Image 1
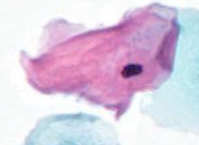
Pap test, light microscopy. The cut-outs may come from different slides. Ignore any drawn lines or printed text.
{"finding": "superficial squamous cell(s)", "category": "normal cellular component"}
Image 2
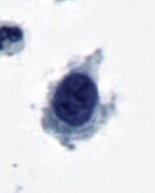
{"finding": "HSIL", "category": "epithelial cell abnormality, squamous"}
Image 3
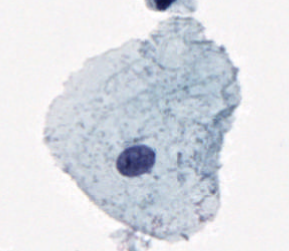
{"finding": "intermediate squamous cell(s)", "category": "normal cellular component"}